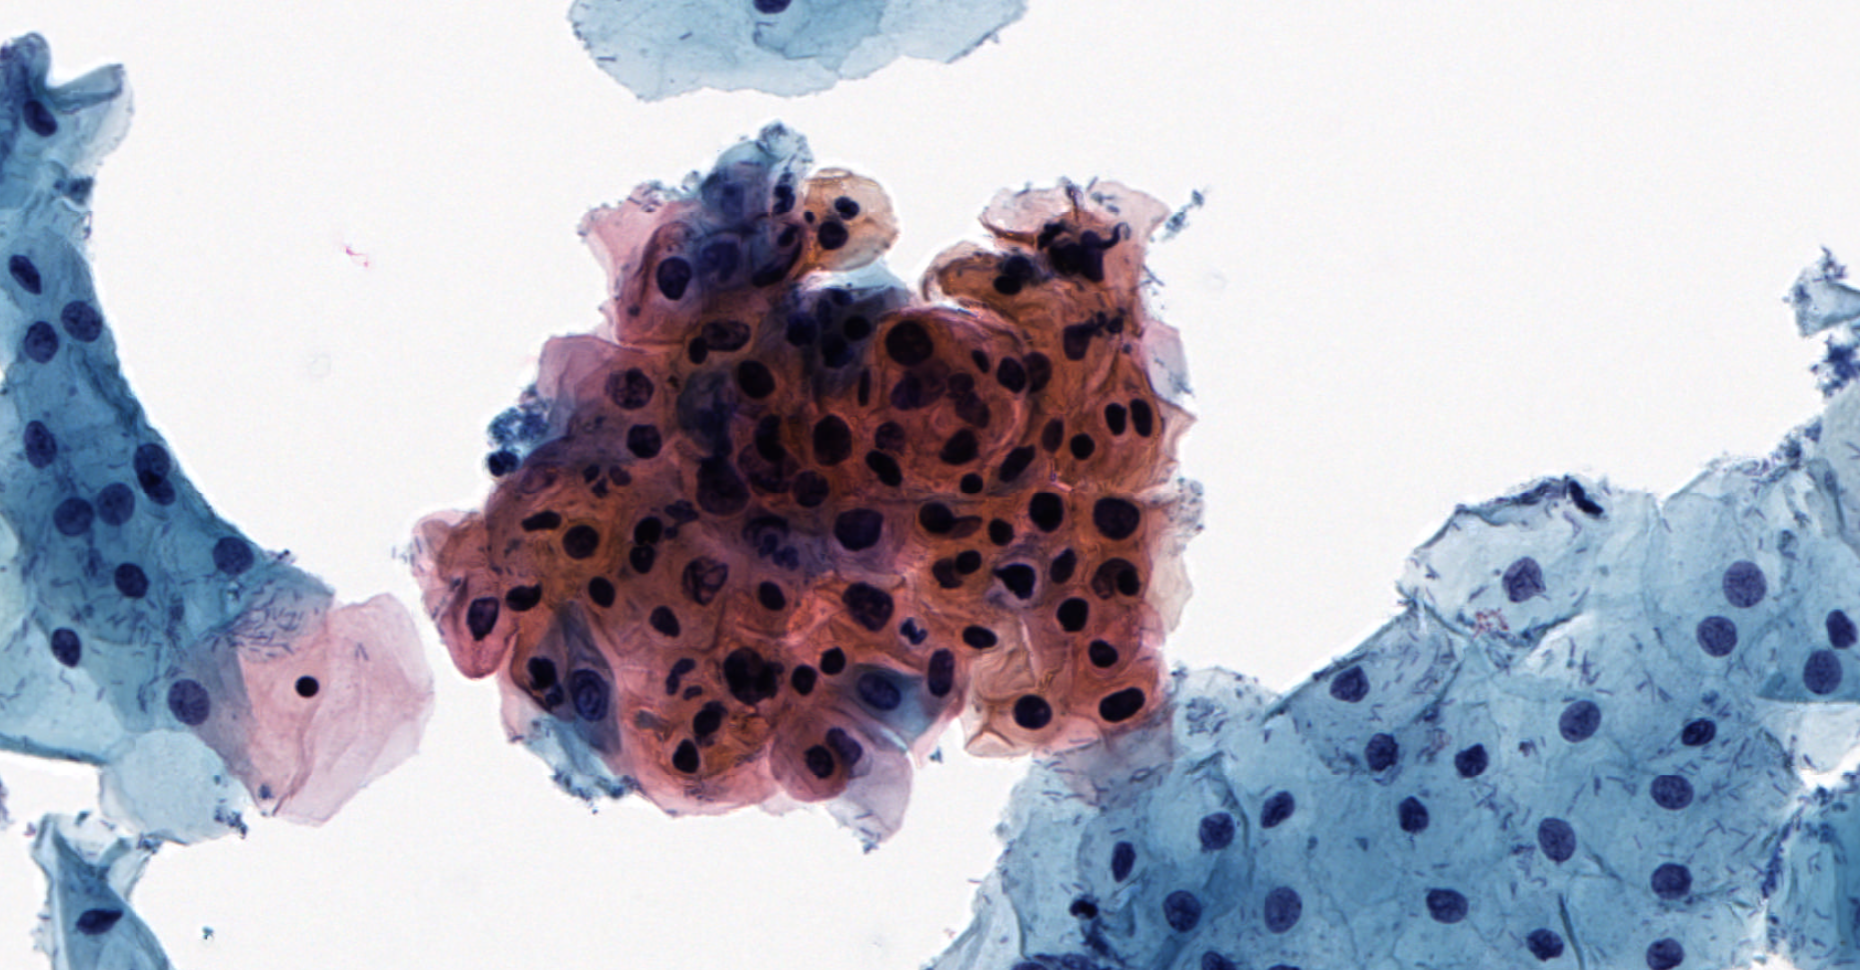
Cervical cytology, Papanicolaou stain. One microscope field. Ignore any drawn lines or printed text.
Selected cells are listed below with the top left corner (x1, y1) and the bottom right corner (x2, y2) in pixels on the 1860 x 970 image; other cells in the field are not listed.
Intermediate squamous cell(s) at x1=1272, y1=429, x2=1849, y2=960